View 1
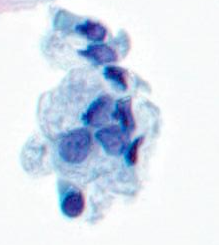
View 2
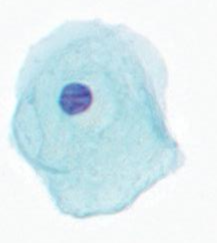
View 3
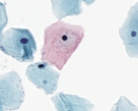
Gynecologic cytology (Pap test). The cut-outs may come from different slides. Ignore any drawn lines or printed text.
View 1: endocervical cell(s)
View 2: intermediate squamous cell(s)
View 3: superficial squamous cell(s)